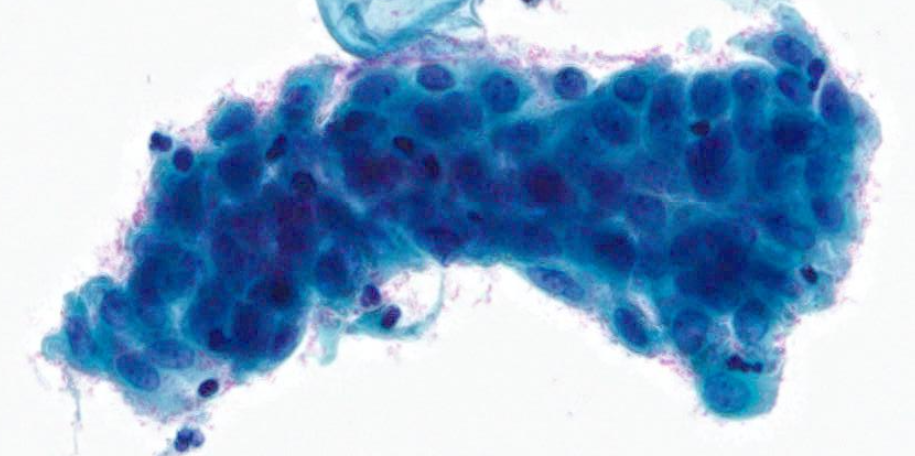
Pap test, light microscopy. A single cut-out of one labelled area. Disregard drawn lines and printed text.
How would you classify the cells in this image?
Read as squamous metaplasia.